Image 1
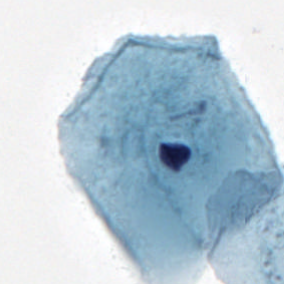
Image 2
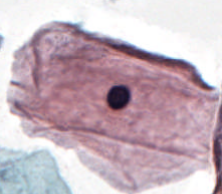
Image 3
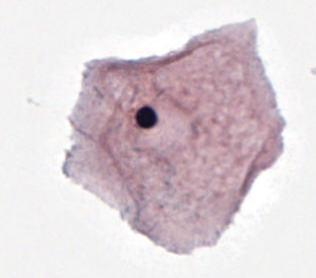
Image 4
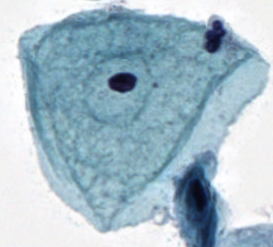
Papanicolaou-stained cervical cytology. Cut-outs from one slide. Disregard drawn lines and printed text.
Image 1: superficial squamous cell(s)
Image 2: superficial squamous cell(s)
Image 3: superficial squamous cell(s)
Image 4: superficial squamous cell(s)